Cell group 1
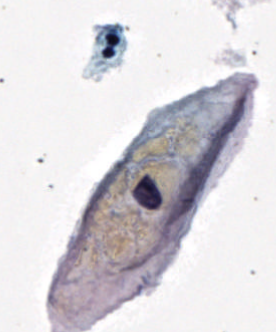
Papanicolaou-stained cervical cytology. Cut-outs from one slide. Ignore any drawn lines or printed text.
Seen here: superficial squamous cell(s) (category: normal cellular component).
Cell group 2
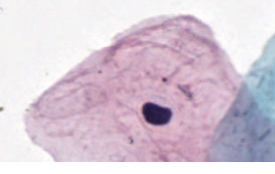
Seen here: superficial squamous cell(s) (category: normal cellular component).
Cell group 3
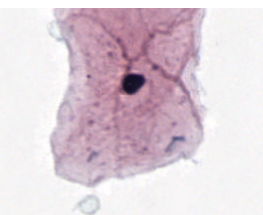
The finding here is superficial squamous cell(s).
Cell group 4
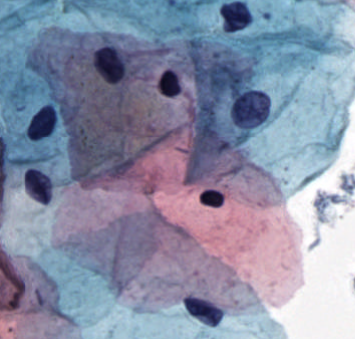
Interpretation: superficial squamous cell(s).
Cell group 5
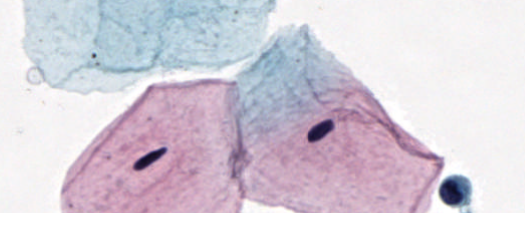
Interpretation: superficial squamous cell(s).